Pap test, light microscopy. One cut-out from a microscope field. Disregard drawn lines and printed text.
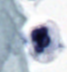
Finding: polymorphonuclear neutrophil(s)